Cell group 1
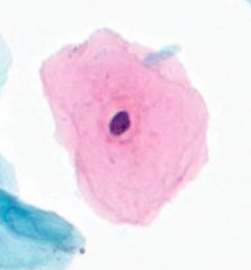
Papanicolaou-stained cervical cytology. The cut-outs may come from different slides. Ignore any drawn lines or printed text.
{"finding": "superficial squamous cell(s)", "category": "normal cellular component"}
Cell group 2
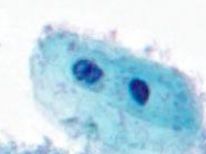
{"finding": "Gardnerella vaginalis", "category": "organism"}
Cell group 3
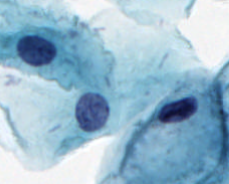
{"finding": "intermediate squamous cell(s)", "category": "normal cellular component"}
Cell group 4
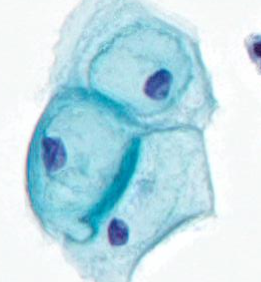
{"finding": "intermediate squamous cell(s)", "category": "normal cellular component"}
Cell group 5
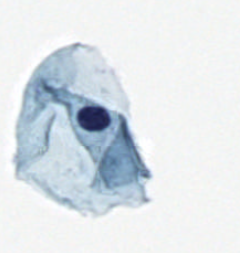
{"finding": "intermediate squamous cell(s)", "category": "normal cellular component"}
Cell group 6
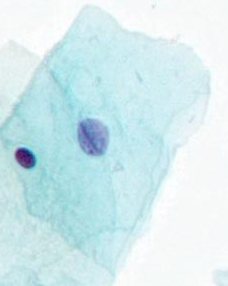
{"finding": "intermediate squamous cell(s)", "category": "normal cellular component"}
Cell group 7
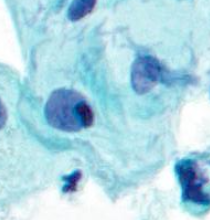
{"finding": "ASC-US", "category": "epithelial cell abnormality, squamous"}
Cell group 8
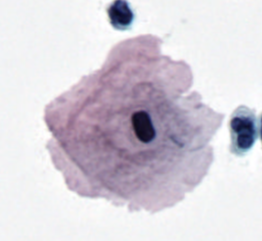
{"finding": "superficial squamous cell(s)", "category": "normal cellular component"}